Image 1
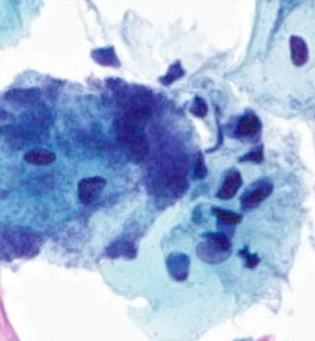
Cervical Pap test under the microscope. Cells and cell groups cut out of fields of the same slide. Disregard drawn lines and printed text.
This shows endocervical cell(s).
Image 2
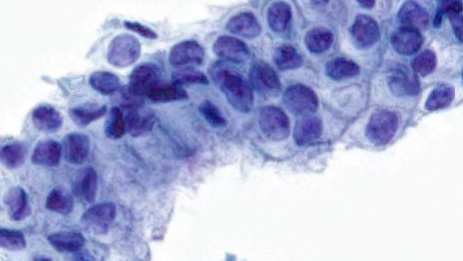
Seen here: endocervical cell(s) (category: normal cellular component).
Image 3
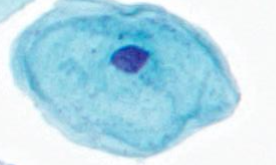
The finding here is intermediate squamous cell(s).
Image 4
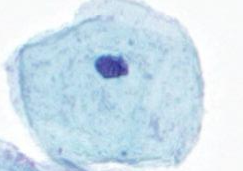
Intermediate squamous cell(s). Category: normal cellular component.
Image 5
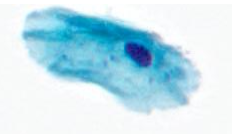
This shows intermediate squamous cell(s).